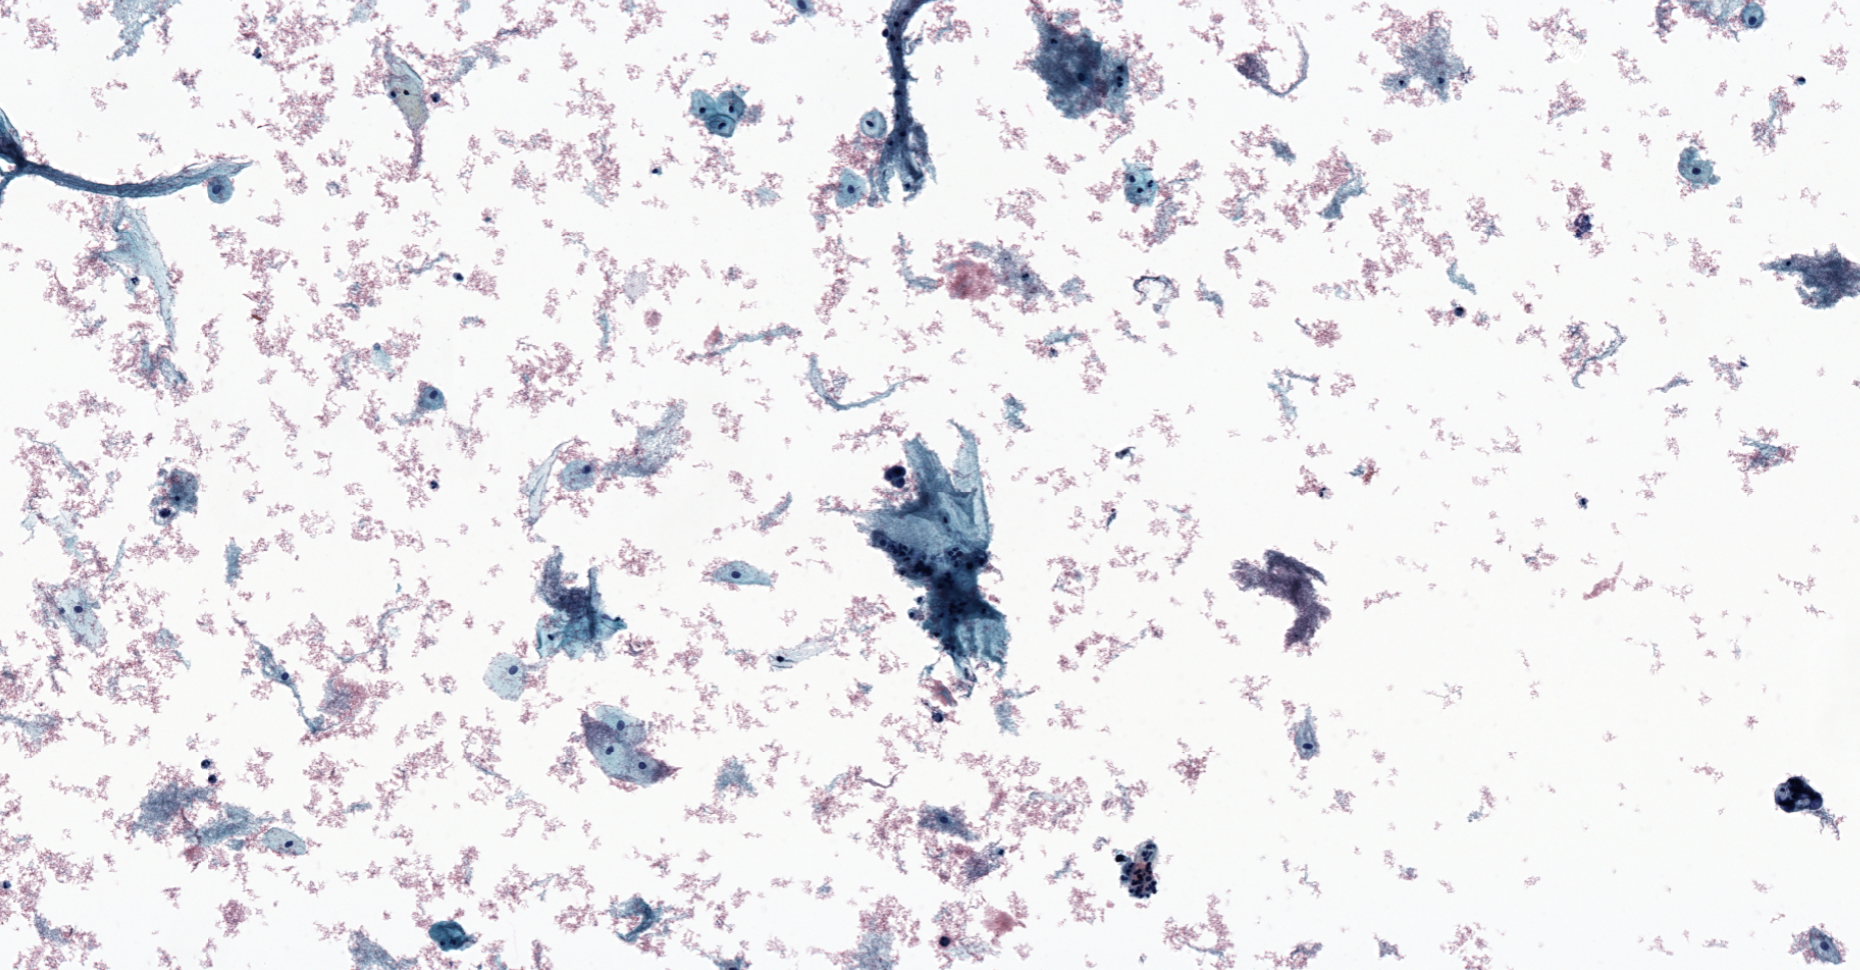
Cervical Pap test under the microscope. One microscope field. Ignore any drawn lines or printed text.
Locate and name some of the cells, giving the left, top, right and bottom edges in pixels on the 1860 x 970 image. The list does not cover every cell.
- left=147, top=488, right=206, bottom=541: squamous metaplasia
- left=192, top=160, right=266, bottom=209: squamous metaplasia
- left=404, top=344, right=509, bottom=438: squamous metaplasia
- left=669, top=62, right=771, bottom=150: squamous metaplasia
- left=832, top=96, right=954, bottom=226: squamous metaplasia